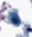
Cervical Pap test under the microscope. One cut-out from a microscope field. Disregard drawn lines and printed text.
The finding here is squamous metaplasia.